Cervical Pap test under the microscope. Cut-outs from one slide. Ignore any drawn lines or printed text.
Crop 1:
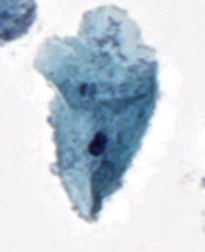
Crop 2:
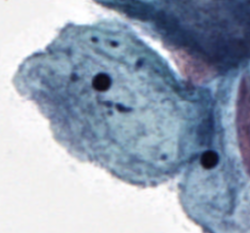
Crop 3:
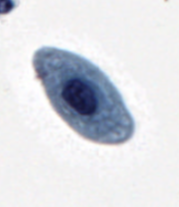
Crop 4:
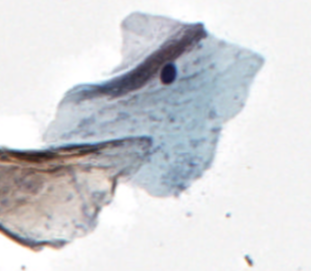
{"crop_1": "superficial squamous cell(s)", "crop_2": "superficial squamous cell(s)", "crop_3": "squamous metaplasia", "crop_4": "superficial squamous cell(s)"}